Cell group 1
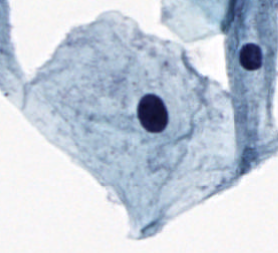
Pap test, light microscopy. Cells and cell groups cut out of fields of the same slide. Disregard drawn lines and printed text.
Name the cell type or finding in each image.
Read as intermediate squamous cell(s).
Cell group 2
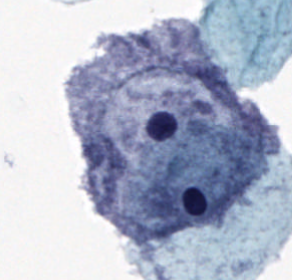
Seen here: shift in flora suggestive of bacterial vaginosis (category: organism).
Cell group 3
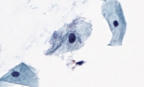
Interpretation: intermediate squamous cell(s).
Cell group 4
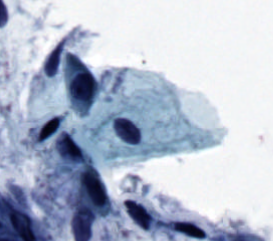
Read as intermediate squamous cell(s).
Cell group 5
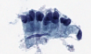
The finding here is endocervical glandular cell(s).